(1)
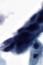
Gynecologic cytology (Pap test).
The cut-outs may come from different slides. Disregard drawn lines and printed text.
Finding: endometrial cells
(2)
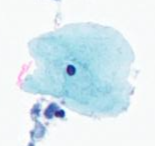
Finding: superficial squamous cell(s)
Category: normal cellular component
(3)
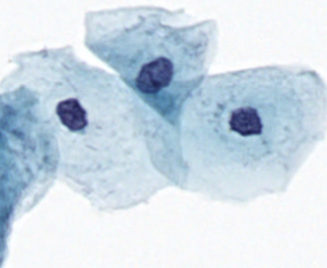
Finding: intermediate squamous cell(s)
Category: normal cellular component
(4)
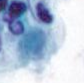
Finding: Trichomonas vaginalis
Category: organism